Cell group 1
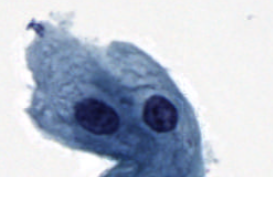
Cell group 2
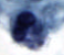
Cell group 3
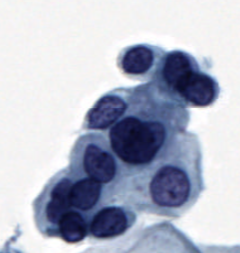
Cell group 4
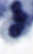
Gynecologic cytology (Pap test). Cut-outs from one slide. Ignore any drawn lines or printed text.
Cell group 1: ASC-US
Cell group 2: neutrophil(s)
Cell group 3: high-grade squamous intraepithelial lesion (HSIL)
Cell group 4: neutrophil(s)